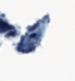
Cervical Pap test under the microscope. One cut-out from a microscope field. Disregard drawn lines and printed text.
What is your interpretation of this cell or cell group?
Read as Gardnerella vaginalis.